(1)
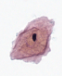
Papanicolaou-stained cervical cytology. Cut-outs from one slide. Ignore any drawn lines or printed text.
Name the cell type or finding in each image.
This shows superficial squamous cell(s).
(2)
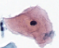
Seen here: superficial squamous cell(s) (category: normal cellular component).
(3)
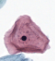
Read as superficial squamous cell(s).
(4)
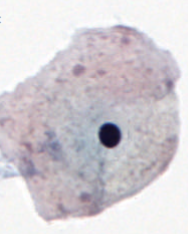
Read as superficial squamous cell(s).
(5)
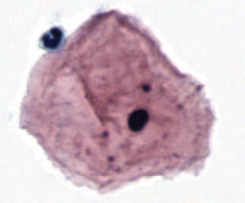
This shows superficial squamous cell(s).
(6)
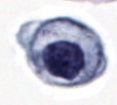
Interpretation: HSIL.